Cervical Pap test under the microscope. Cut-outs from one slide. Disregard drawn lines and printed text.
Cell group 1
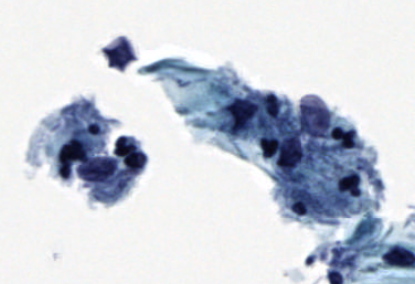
{"finding": "neutrophil(s)"}
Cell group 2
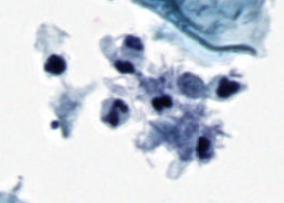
{"finding": "neutrophil(s)"}